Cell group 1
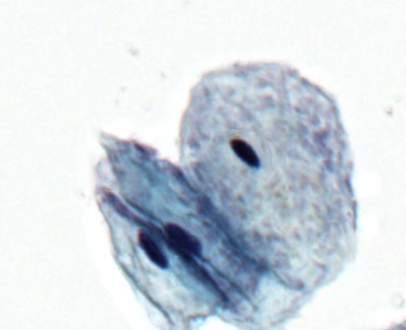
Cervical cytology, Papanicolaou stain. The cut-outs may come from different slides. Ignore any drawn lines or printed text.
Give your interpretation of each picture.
This shows superficial squamous cell(s).
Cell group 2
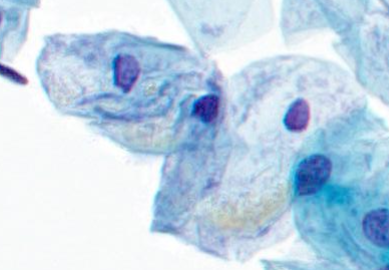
High-grade squamous intraepithelial lesion (HSIL). Category: epithelial cell abnormality, squamous.
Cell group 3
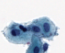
Parabasal cell(s). Category: normal cellular component.
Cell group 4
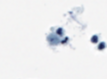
The finding here is Trichomonas vaginalis.
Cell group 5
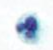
The finding here is neutrophil(s).